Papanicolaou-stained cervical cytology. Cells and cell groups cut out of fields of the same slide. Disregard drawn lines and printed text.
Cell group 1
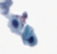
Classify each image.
Squamous metaplasia.
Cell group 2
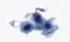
The finding here is squamous metaplasia.
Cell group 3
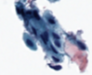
Seen here: squamous metaplasia (category: non-neoplastic finding).
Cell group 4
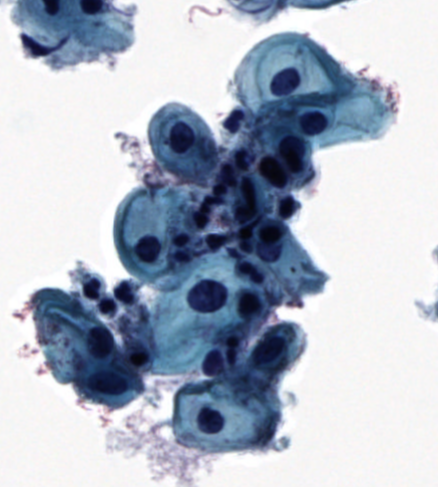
Atypical squamous cells of undetermined significance (ASC-US). Category: epithelial cell abnormality, squamous.
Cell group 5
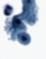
Squamous metaplasia. Category: non-neoplastic finding.